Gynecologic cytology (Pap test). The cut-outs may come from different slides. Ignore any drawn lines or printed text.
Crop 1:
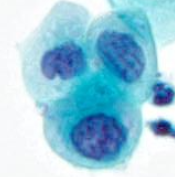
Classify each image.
Seen here: high-grade squamous intraepithelial lesion (HSIL) (category: epithelial cell abnormality, squamous).
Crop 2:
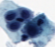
Read as atypical squamous cells, cannot exclude HSIL (ASC-H).
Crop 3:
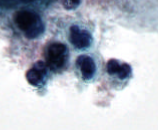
Read as neutrophil(s).
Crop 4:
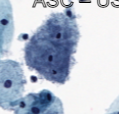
Read as Gardnerella vaginalis.
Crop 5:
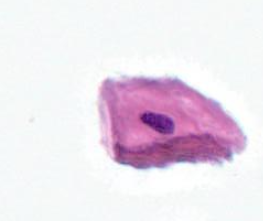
Read as superficial squamous cell(s).
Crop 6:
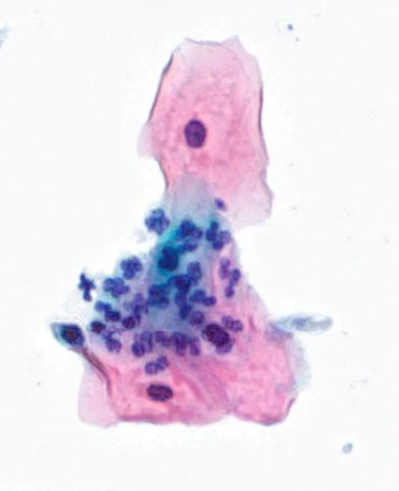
Seen here: superficial squamous cell(s) (category: normal cellular component).
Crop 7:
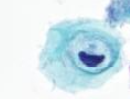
Read as LSIL.
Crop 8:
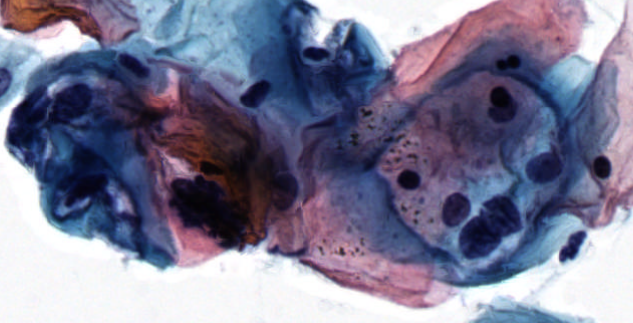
Read as LSIL.